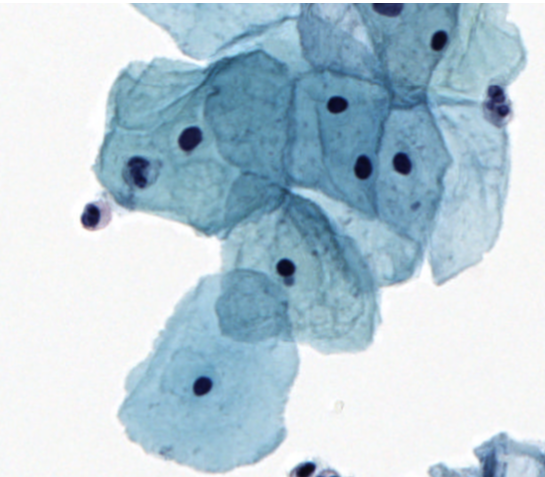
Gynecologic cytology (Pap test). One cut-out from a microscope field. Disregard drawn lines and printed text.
Superficial squamous cell(s). Category: normal cellular component.